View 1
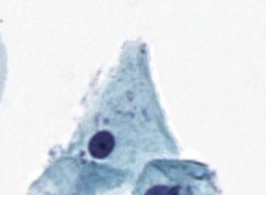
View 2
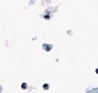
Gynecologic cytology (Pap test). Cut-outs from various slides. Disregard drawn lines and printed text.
View 1: intermediate squamous cell(s)
View 2: Trichomonas vaginalis